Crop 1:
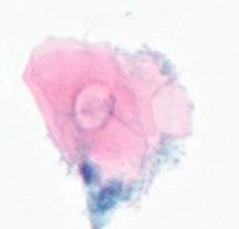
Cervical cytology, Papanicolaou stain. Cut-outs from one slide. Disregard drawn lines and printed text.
This shows superficial squamous cell(s).
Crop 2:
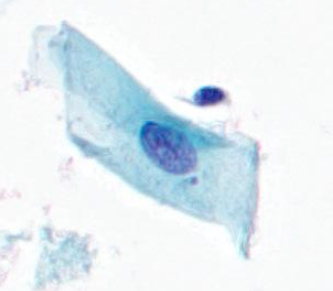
Intermediate squamous cell(s). Category: normal cellular component.
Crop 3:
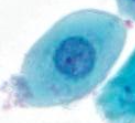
This shows squamous metaplasia.
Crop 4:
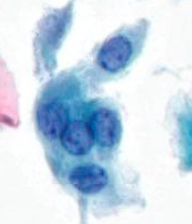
Read as endocervical cell(s).
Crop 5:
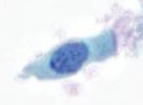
Seen here: tubal metaplasia (category: non-neoplastic finding).